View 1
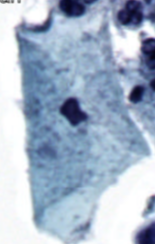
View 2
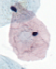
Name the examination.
Pap test, light microscopy.
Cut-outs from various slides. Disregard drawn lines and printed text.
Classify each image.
View 1: superficial squamous cell(s)
View 2: superficial squamous cell(s)